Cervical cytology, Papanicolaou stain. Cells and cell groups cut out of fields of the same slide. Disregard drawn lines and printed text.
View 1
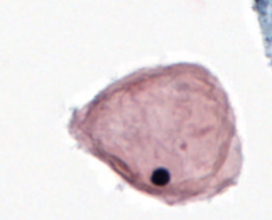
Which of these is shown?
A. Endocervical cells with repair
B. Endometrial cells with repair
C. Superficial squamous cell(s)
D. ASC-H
C. Superficial squamous cell(s)
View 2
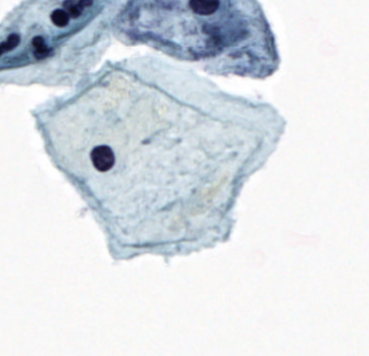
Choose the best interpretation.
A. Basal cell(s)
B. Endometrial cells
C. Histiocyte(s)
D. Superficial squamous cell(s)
D. Superficial squamous cell(s)